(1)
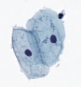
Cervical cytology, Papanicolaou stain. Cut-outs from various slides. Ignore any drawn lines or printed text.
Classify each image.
Read as superficial squamous cell(s).
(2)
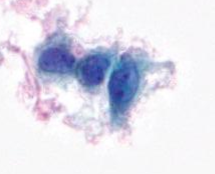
The finding here is high-grade squamous intraepithelial lesion (HSIL).
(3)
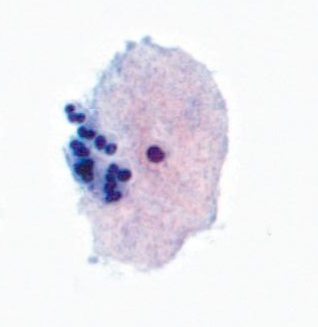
Superficial squamous cell(s). Category: normal cellular component.
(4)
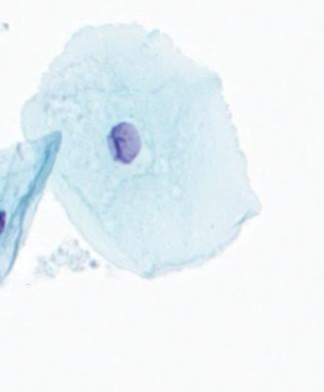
Seen here: intermediate squamous cell(s) (category: normal cellular component).
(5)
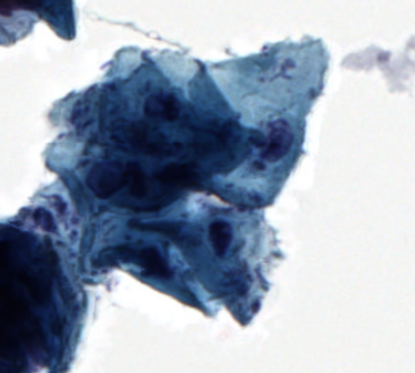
Intermediate squamous cell(s). Category: normal cellular component.
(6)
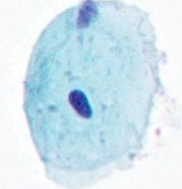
Seen here: superficial squamous cell(s) (category: normal cellular component).
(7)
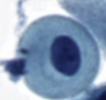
Read as parabasal cell(s).
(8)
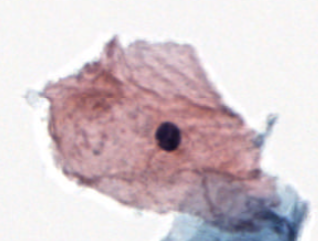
This shows superficial squamous cell(s).